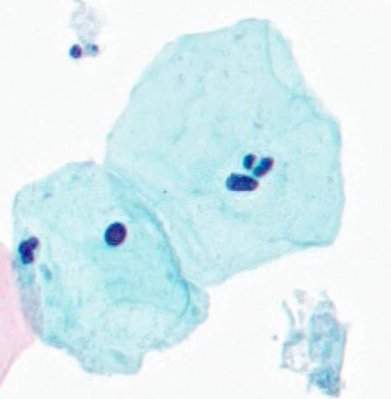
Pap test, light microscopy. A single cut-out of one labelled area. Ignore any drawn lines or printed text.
Seen here: superficial squamous cell(s) (category: normal cellular component).